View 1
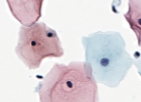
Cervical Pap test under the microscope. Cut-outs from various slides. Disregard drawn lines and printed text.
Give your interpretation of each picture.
This shows superficial squamous cell(s).
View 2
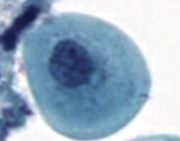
Seen here: squamous metaplasia (category: non-neoplastic finding).
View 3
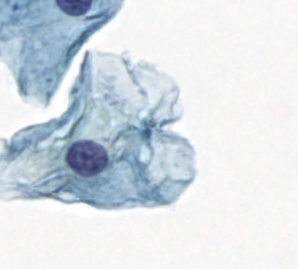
Seen here: intermediate squamous cell(s) (category: normal cellular component).
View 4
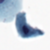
Squamous metaplasia.